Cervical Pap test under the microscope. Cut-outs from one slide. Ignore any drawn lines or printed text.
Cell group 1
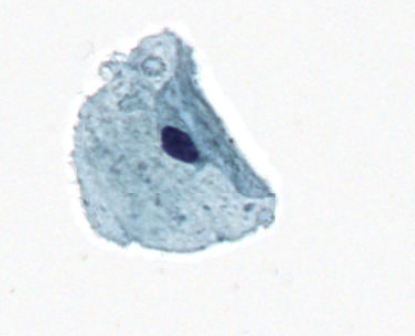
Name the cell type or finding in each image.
Read as intermediate squamous cell(s).
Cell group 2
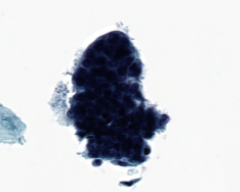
This shows atypical glandular cells, favor neoplastic.
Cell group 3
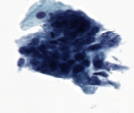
Interpretation: atypical glandular cells, NOS.
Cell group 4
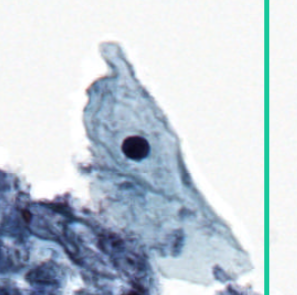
Intermediate squamous cell(s). Category: normal cellular component.
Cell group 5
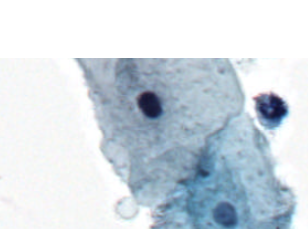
Read as intermediate squamous cell(s).